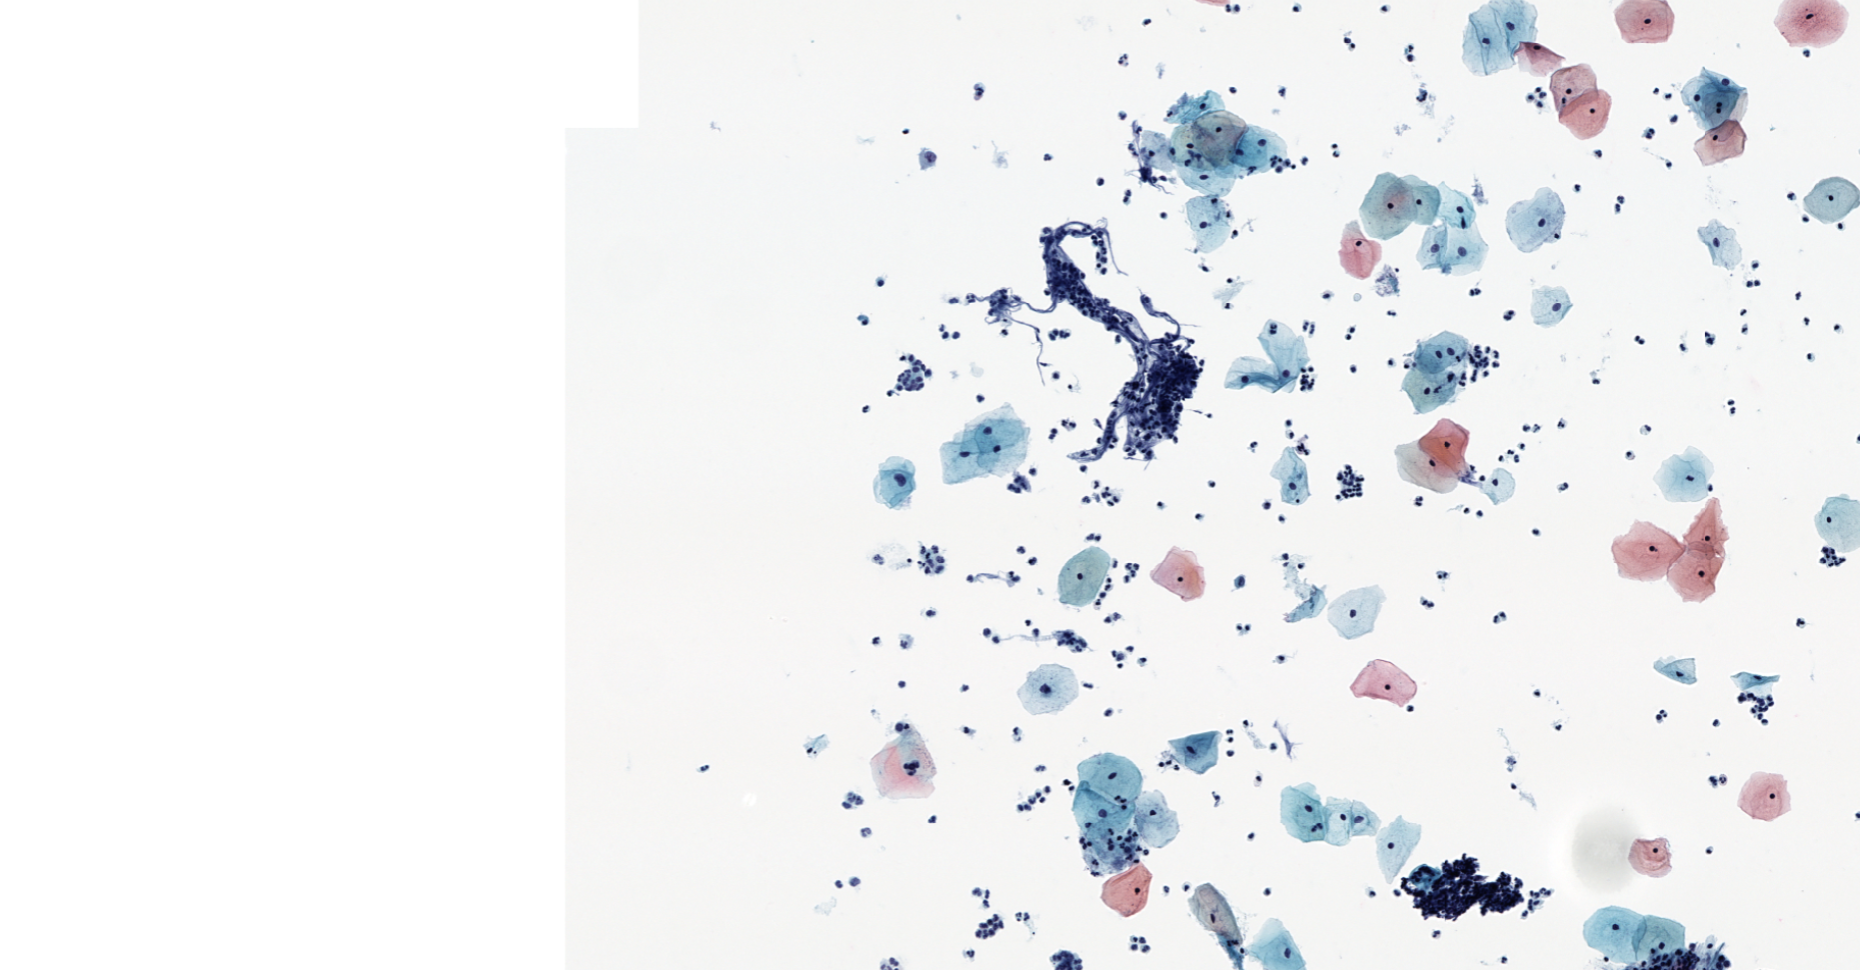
Cervical Pap test under the microscope.
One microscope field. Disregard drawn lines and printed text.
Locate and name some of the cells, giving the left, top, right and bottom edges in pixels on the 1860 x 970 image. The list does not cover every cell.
Intermediate squamous cell(s) at left=846, top=438, right=977, bottom=532